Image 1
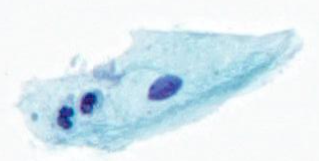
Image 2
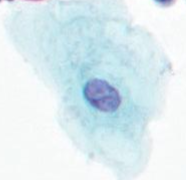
Pap test, light microscopy.
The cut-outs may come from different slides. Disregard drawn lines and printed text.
Image 1: intermediate squamous cell(s)
Image 2: intermediate squamous cell(s)